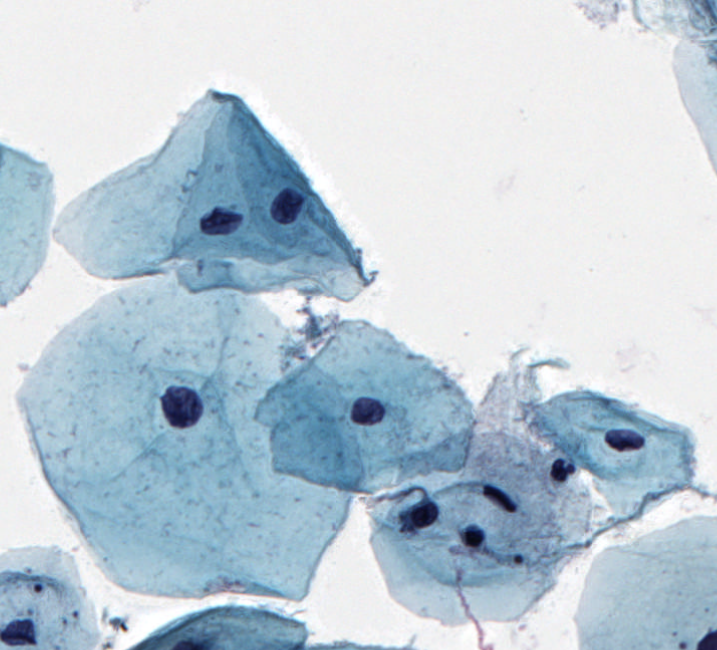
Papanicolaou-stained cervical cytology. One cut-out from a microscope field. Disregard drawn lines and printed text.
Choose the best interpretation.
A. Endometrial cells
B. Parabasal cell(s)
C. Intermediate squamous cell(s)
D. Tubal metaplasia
C. Intermediate squamous cell(s)